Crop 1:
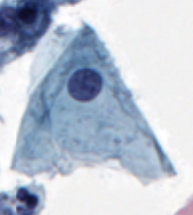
Cervical cytology, Papanicolaou stain.
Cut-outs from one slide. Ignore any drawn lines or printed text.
Finding: intermediate squamous cell(s)
Category: normal cellular component
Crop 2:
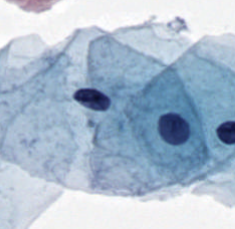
Finding: intermediate squamous cell(s)
Category: normal cellular component
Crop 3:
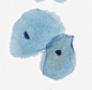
Finding: intermediate squamous cell(s)
Category: normal cellular component
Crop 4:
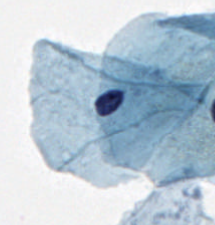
Finding: intermediate squamous cell(s)
Category: normal cellular component